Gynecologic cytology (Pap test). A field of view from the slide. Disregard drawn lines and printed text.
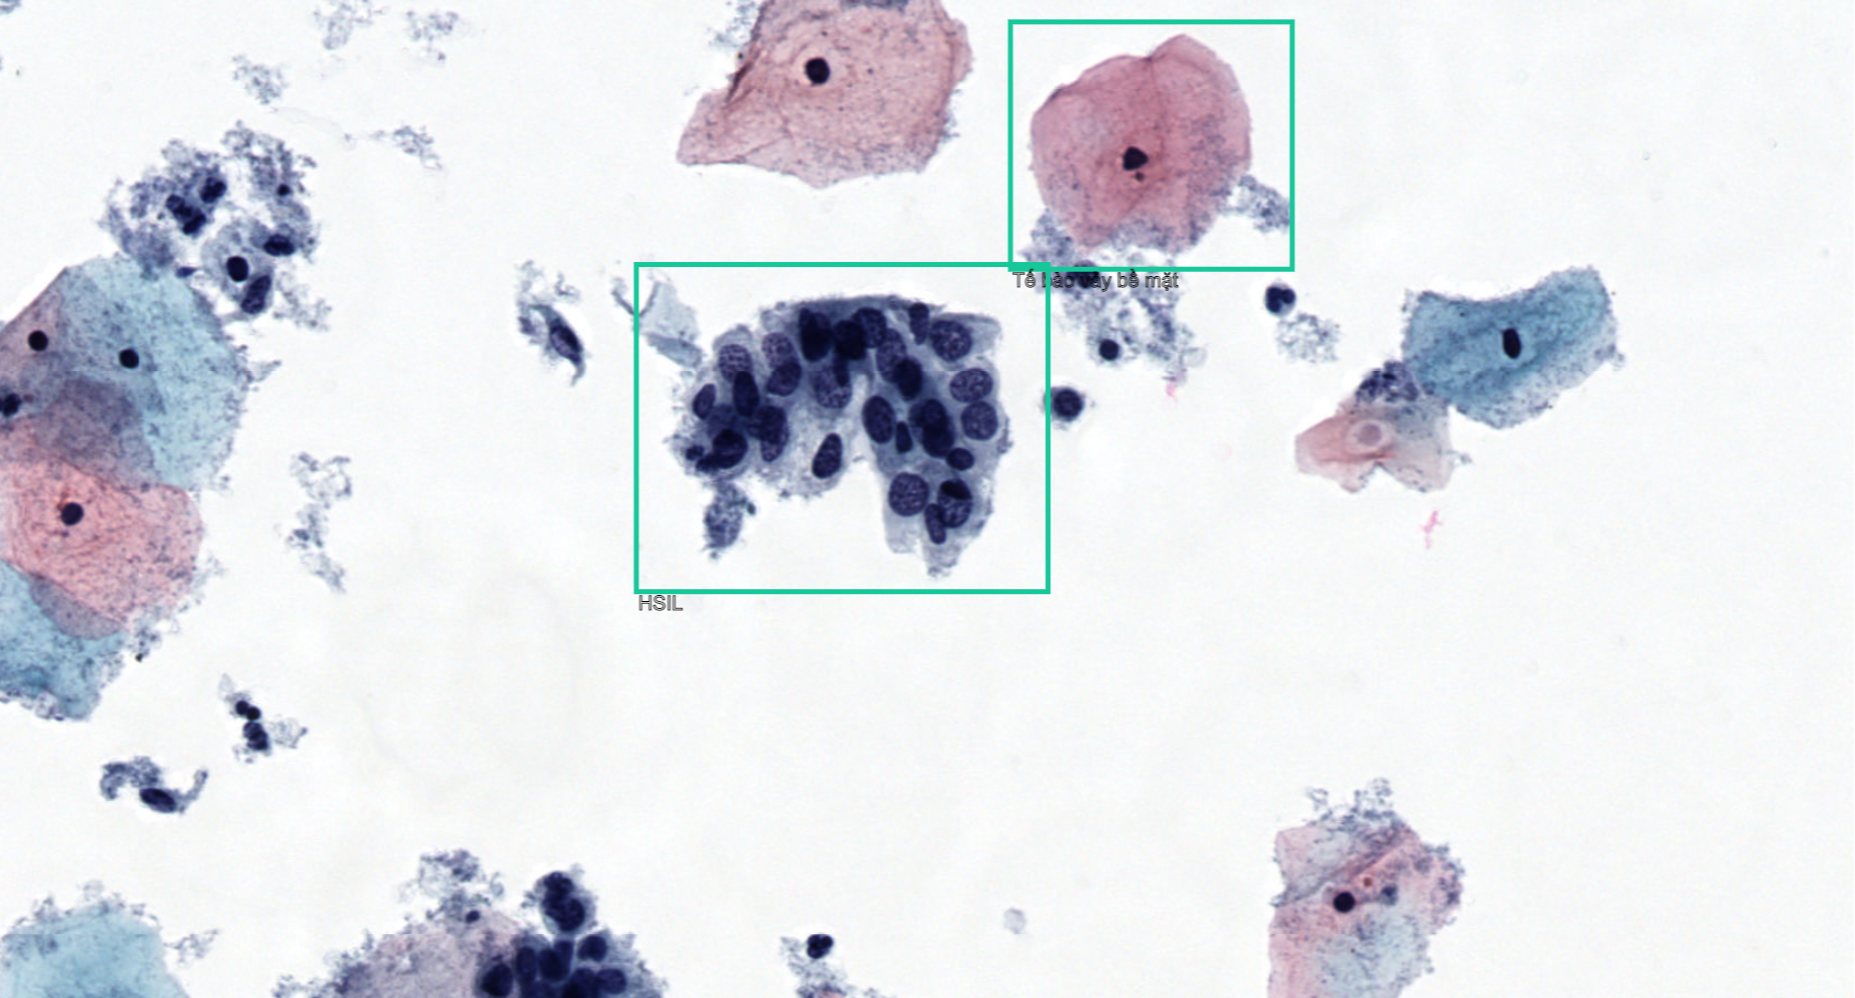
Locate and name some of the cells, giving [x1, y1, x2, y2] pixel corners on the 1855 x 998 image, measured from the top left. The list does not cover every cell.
- [0, 236, 261, 501]: Gardnerella vaginalis (shift in flora suggestive of bacterial vaginosis)
- [637, 265, 1049, 592]: high-grade squamous intraepithelial lesion (HSIL)
- [653, 0, 975, 211]: superficial squamous cell(s)
- [1011, 22, 1293, 269]: superficial squamous cell(s)